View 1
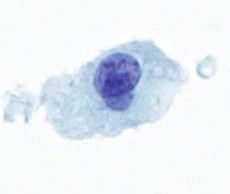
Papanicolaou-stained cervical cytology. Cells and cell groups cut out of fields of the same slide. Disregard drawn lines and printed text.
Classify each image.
Seen here: ASC-H (category: epithelial cell abnormality, squamous).
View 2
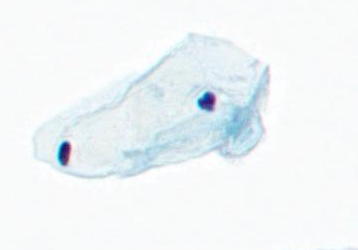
Seen here: superficial squamous cell(s) (category: normal cellular component).
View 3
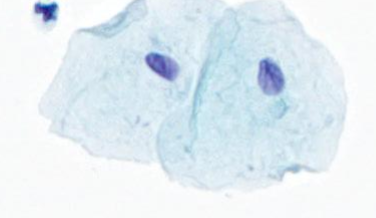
Read as intermediate squamous cell(s).
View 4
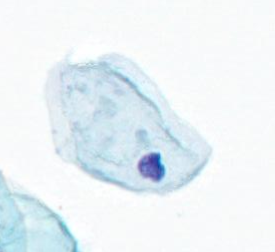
Interpretation: superficial squamous cell(s).